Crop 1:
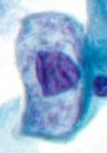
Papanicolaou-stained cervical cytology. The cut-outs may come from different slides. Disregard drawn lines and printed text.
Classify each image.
Low-grade squamous intraepithelial lesion (LSIL). Category: epithelial cell abnormality, squamous.
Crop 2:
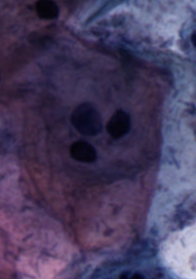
Superficial squamous cell(s).
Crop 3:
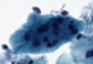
Seen here: squamous metaplasia (category: non-neoplastic finding).
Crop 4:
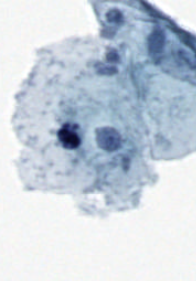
The finding here is Gardnerella vaginalis (shift in flora suggestive of bacterial vaginosis).
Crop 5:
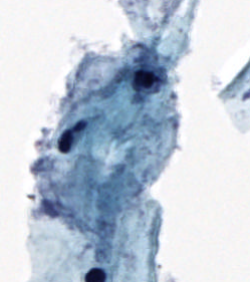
Gardnerella vaginalis (shift in flora suggestive of bacterial vaginosis).